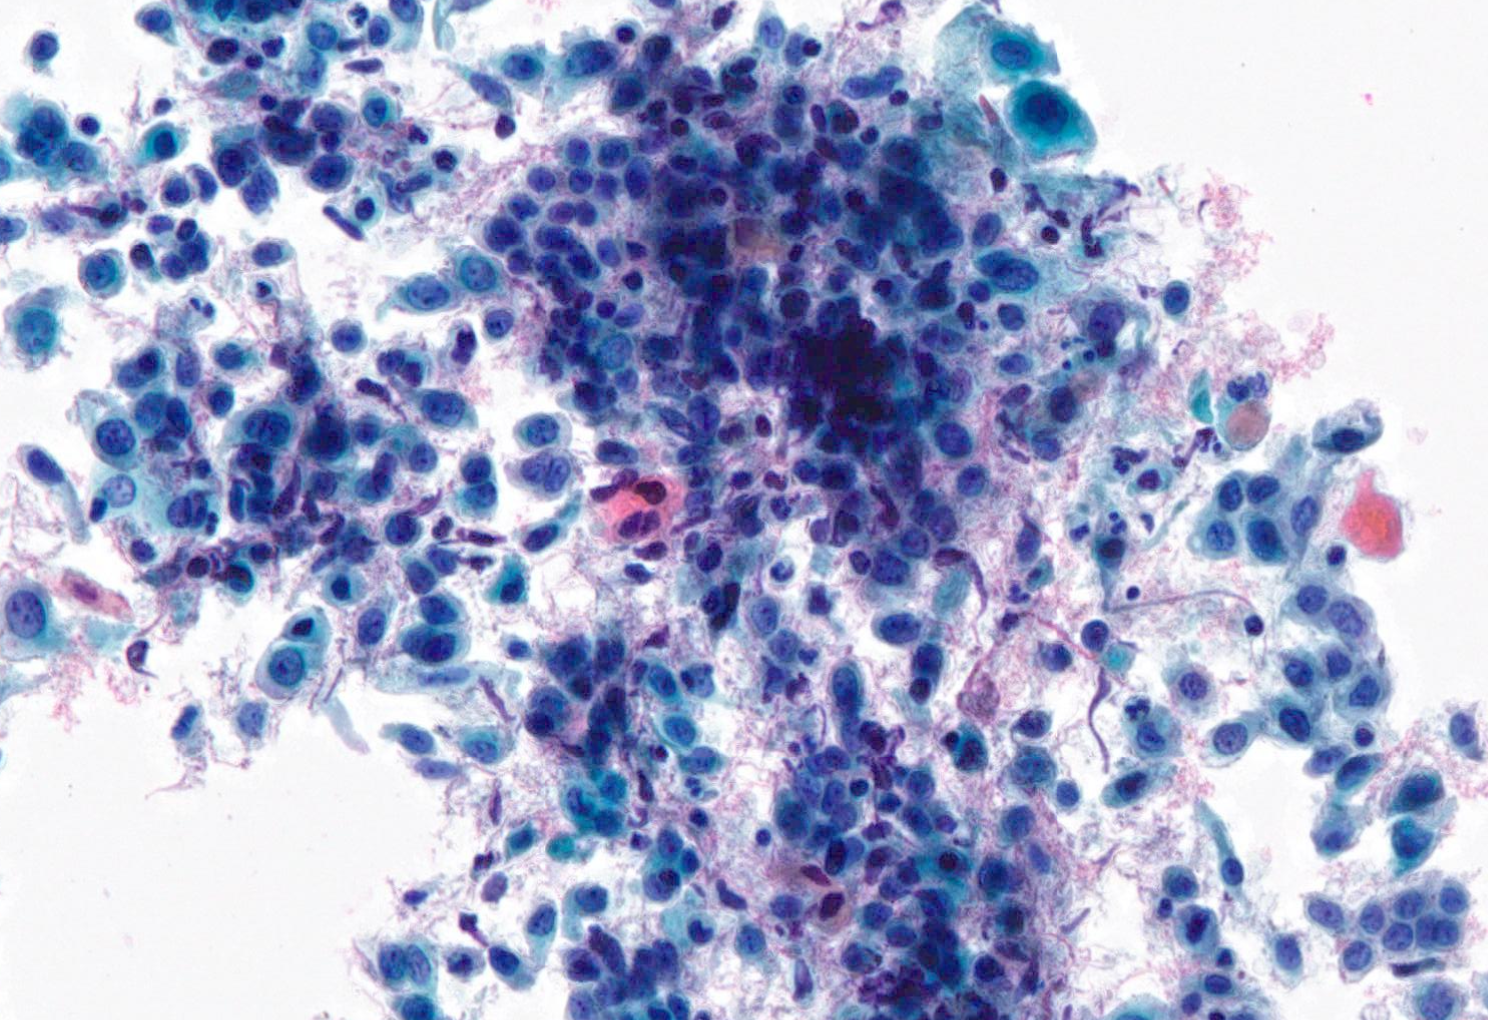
Gynecologic cytology (Pap test).
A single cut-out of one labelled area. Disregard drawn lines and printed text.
Squamous cell carcinoma (SCC). Category: epithelial cell abnormality, squamous.